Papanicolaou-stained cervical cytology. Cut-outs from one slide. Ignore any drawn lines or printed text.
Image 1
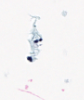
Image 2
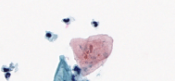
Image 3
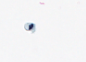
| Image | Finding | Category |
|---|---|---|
| 1 | polymorphonuclear neutrophil(s) | - |
| 2 | keratotic change | non-neoplastic finding |
| 3 | polymorphonuclear neutrophil(s) | - |